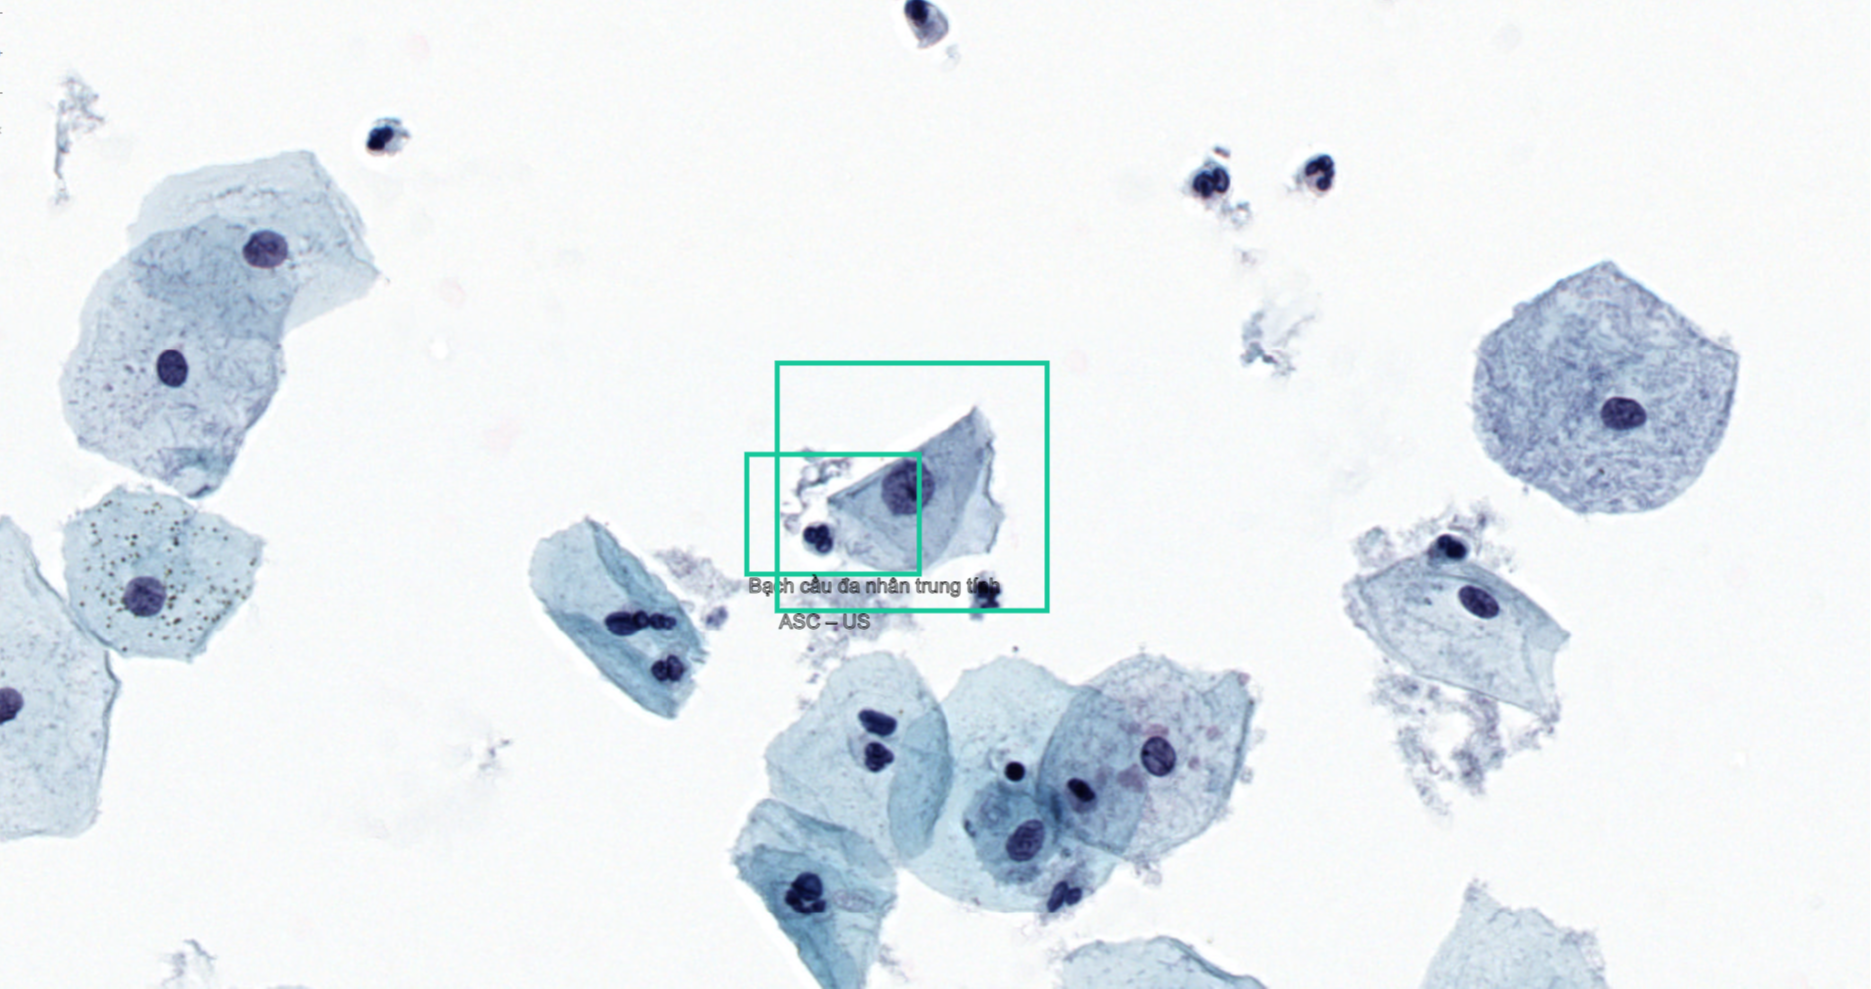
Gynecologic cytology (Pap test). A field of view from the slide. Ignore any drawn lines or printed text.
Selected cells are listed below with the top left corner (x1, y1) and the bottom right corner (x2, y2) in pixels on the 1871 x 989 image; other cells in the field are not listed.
- x1=778, y1=364, x2=1048, y2=611: atypical squamous cells of undetermined significance (ASC-US)